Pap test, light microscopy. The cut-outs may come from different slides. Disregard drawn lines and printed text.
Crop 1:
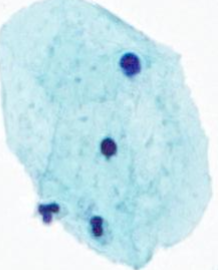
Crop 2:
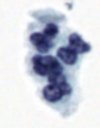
Crop 1: superficial squamous cell(s)
Crop 2: neutrophil(s)